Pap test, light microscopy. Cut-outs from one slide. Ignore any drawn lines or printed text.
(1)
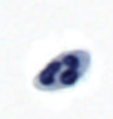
Read as polymorphonuclear neutrophil(s).
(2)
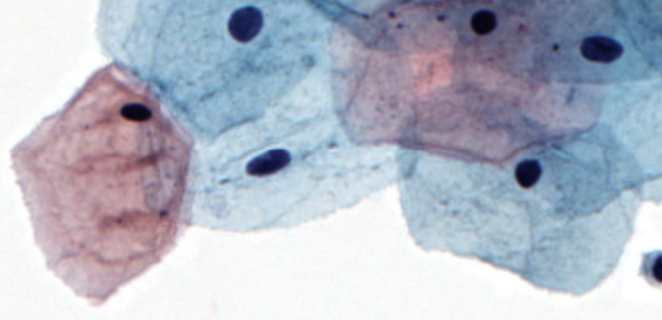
Superficial squamous cell(s).
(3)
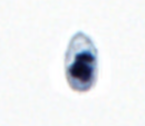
Interpretation: polymorphonuclear neutrophil(s).